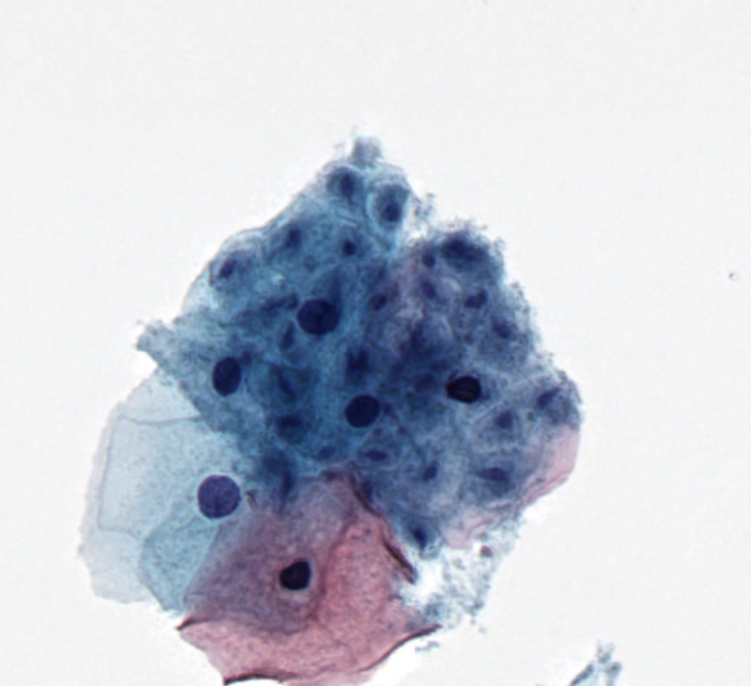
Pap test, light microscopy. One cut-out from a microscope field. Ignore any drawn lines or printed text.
{"finding": "Trichomonas vaginalis", "category": "organism"}